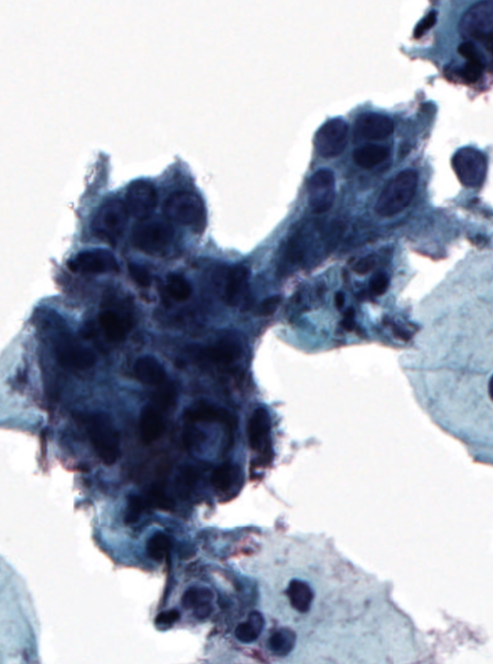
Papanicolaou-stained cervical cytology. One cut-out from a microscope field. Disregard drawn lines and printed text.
Read as squamous metaplasia.